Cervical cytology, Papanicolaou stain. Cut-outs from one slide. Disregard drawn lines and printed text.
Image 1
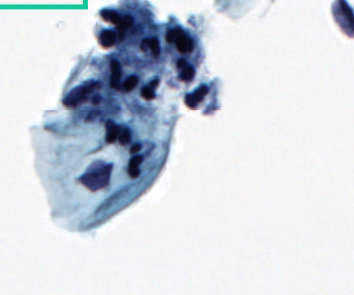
Read as polymorphonuclear neutrophil(s).
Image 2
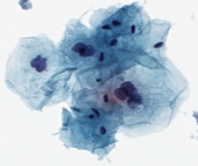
Interpretation: low-grade squamous intraepithelial lesion (LSIL).
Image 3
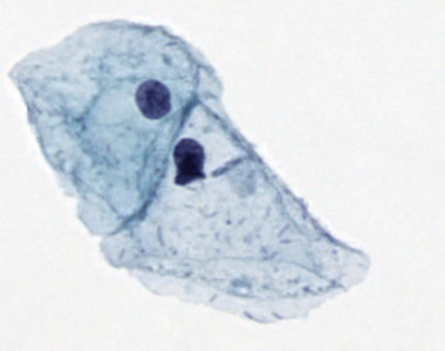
Intermediate squamous cell(s).